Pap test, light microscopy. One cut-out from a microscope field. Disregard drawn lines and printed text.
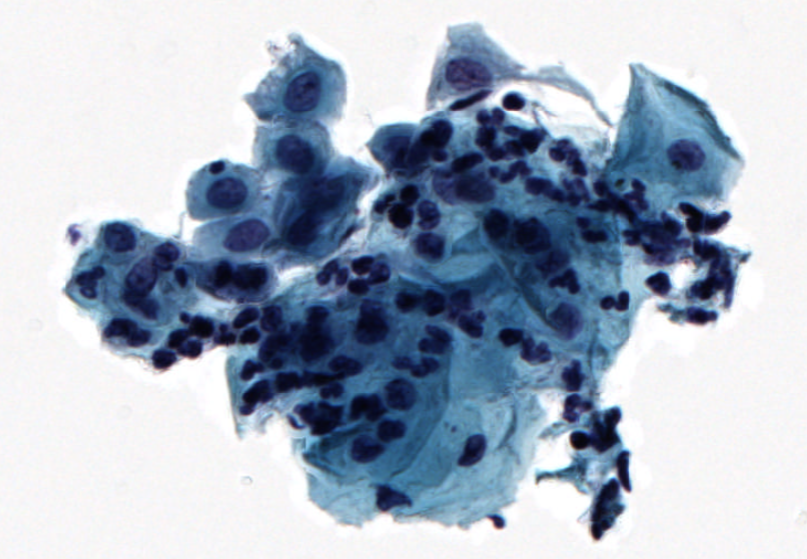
Read as ASC-H.